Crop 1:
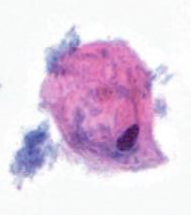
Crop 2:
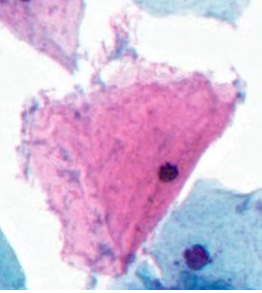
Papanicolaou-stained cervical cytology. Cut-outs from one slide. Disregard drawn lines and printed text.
Crop 1: shift in flora suggestive of bacterial vaginosis
Crop 2: shift in flora suggestive of bacterial vaginosis